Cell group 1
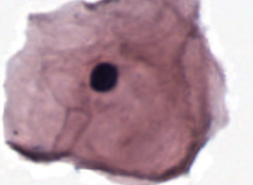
Cervical cytology, Papanicolaou stain.
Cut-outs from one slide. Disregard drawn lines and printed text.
The finding here is superficial squamous cell(s).
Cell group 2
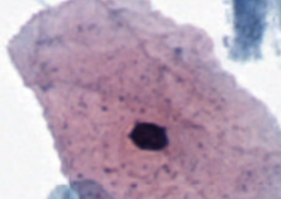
Superficial squamous cell(s).
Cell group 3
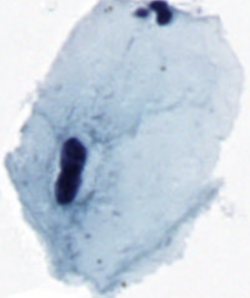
Interpretation: superficial squamous cell(s).
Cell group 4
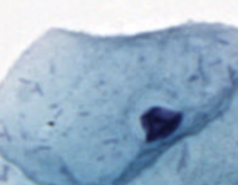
Read as superficial squamous cell(s).
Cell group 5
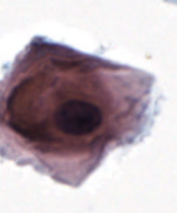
Seen here: superficial squamous cell(s) (category: normal cellular component).
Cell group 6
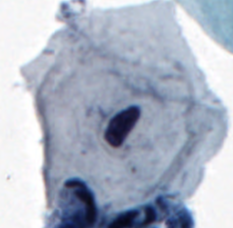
The finding here is superficial squamous cell(s).